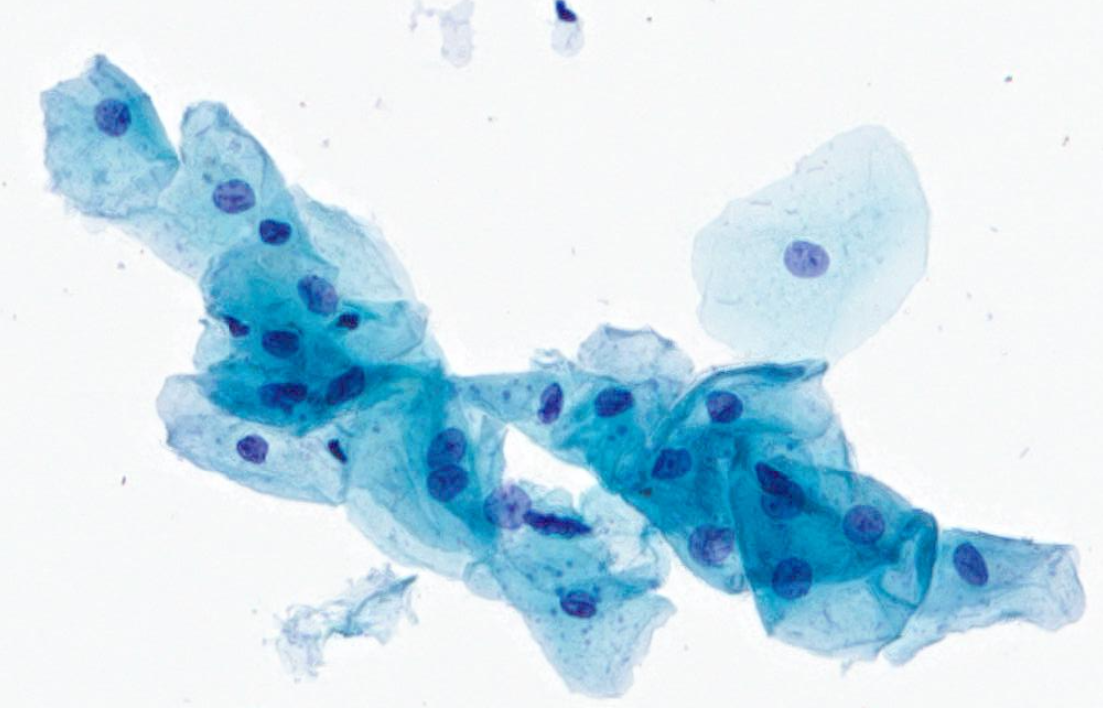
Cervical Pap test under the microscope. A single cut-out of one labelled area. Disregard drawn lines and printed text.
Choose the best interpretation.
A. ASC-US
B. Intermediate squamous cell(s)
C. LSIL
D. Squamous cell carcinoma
B. Intermediate squamous cell(s)